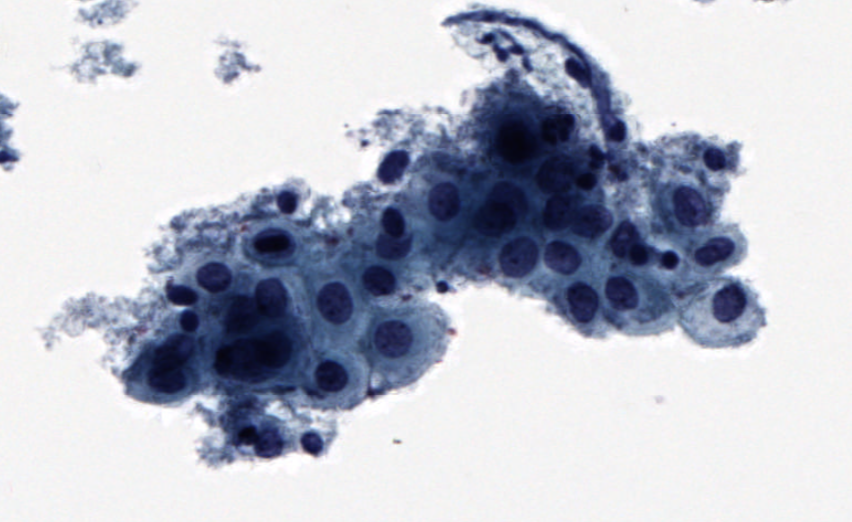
Cervical cytology, Papanicolaou stain.
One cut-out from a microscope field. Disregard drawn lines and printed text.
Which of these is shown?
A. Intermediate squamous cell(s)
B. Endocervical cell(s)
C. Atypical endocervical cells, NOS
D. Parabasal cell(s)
D. Parabasal cell(s)